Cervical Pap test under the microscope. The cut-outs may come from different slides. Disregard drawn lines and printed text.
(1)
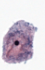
Seen here: superficial squamous cell(s) (category: normal cellular component).
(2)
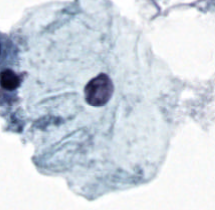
Read as intermediate squamous cell(s).
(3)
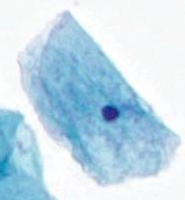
Intermediate squamous cell(s).